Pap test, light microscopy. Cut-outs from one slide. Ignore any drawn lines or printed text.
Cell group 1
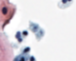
{"finding": "Trichomonas vaginalis", "category": "organism"}
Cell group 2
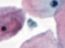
{"finding": "Trichomonas vaginalis", "category": "organism"}
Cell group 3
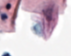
{"finding": "Trichomonas vaginalis", "category": "organism"}
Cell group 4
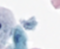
{"finding": "Trichomonas vaginalis", "category": "organism"}
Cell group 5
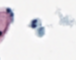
{"finding": "Trichomonas vaginalis", "category": "organism"}
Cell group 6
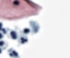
{"finding": "Trichomonas vaginalis", "category": "organism"}